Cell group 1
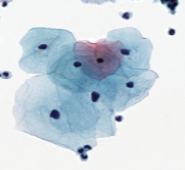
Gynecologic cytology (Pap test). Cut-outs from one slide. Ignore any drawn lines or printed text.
Read as intermediate squamous cell(s).
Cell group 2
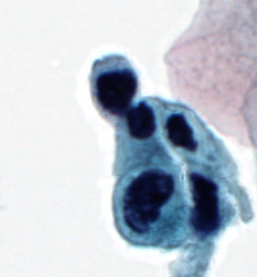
This shows HSIL.
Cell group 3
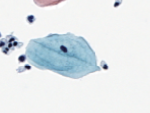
The finding here is superficial squamous cell(s).
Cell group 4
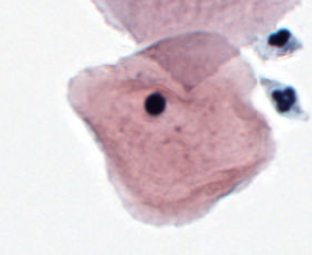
Interpretation: superficial squamous cell(s).
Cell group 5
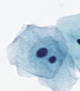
Seen here: intermediate squamous cell(s) (category: normal cellular component).
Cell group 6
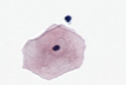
Interpretation: superficial squamous cell(s).